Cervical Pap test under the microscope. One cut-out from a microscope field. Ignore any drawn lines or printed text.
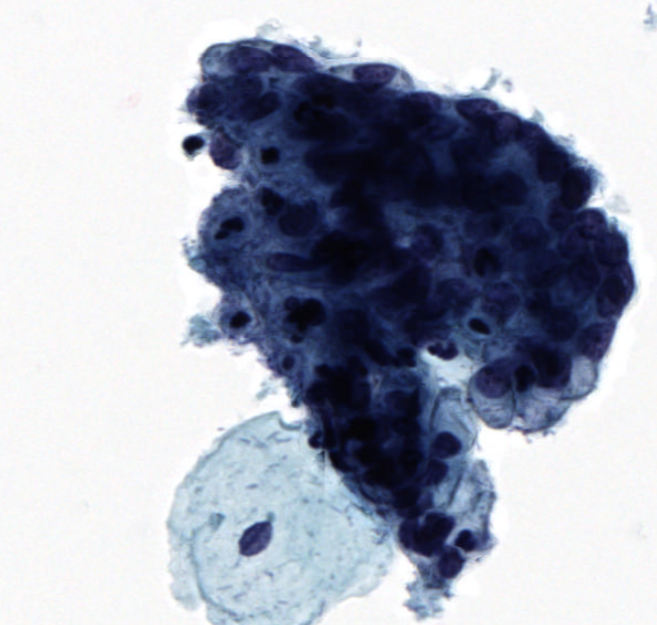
This shows atypical squamous cells of undetermined significance (ASC-US).